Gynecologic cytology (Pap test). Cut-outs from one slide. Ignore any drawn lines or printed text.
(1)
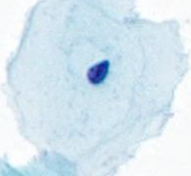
Read as superficial squamous cell(s).
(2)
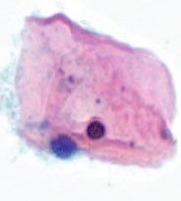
Seen here: superficial squamous cell(s) (category: normal cellular component).
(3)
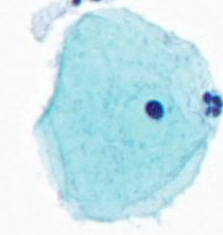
This shows superficial squamous cell(s).
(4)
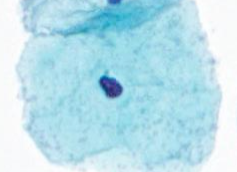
Read as superficial squamous cell(s).
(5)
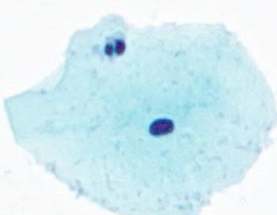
Interpretation: superficial squamous cell(s).